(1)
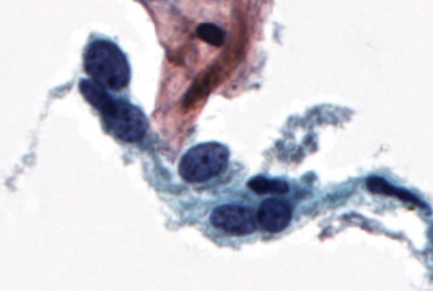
Cervical Pap test under the microscope.
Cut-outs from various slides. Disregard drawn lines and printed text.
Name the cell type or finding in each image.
ASC-H.
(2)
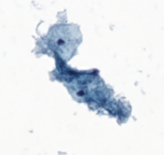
Seen here: shift in flora suggestive of bacterial vaginosis (category: organism).
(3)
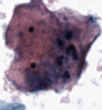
Interpretation: shift in flora suggestive of bacterial vaginosis.
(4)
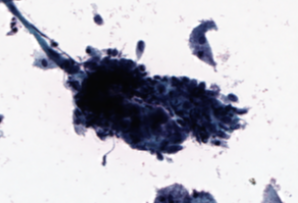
Interpretation: squamous cell(s) with repair.
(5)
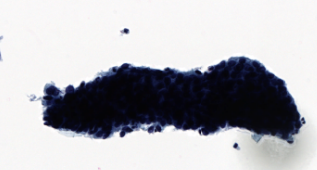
Interpretation: ASC-H.